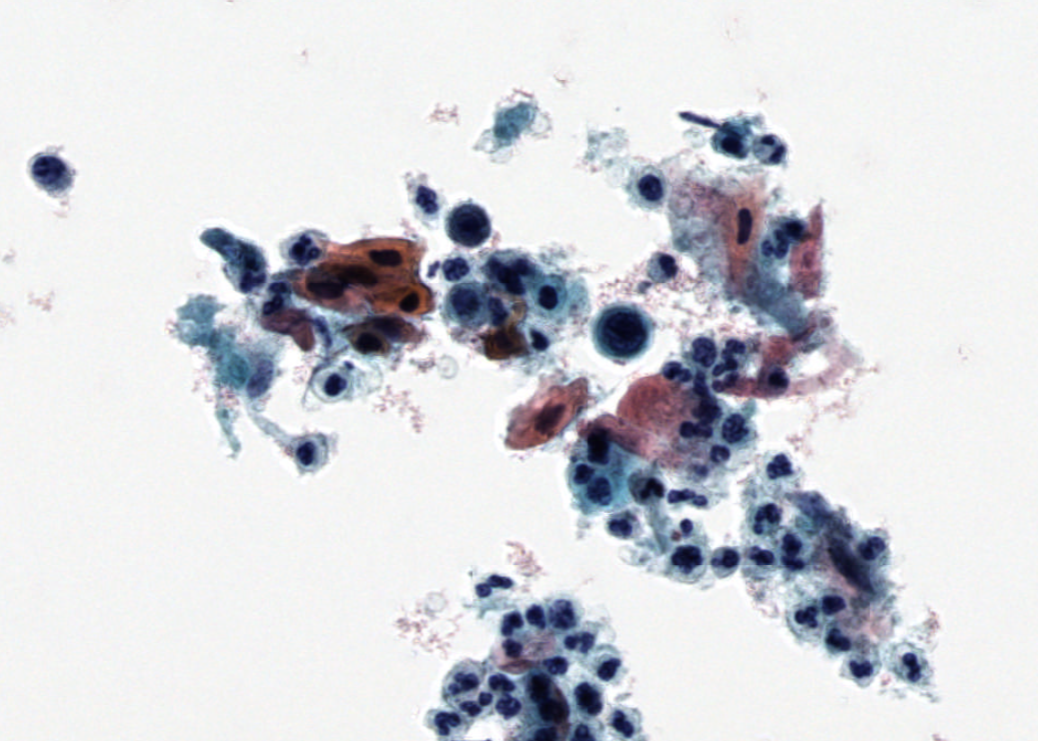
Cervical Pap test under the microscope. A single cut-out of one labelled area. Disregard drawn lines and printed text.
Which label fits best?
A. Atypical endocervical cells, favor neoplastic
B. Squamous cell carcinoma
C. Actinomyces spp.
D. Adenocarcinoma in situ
B. Squamous cell carcinoma